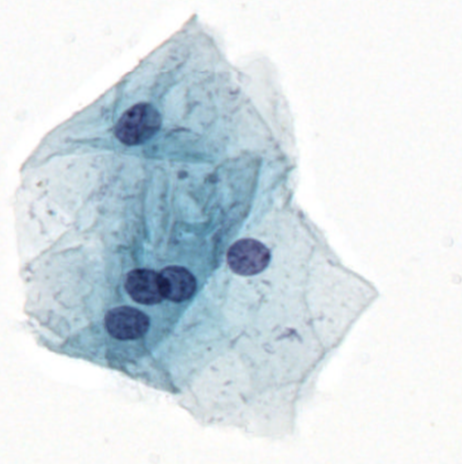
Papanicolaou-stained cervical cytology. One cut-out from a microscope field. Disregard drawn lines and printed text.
Finding: intermediate squamous cell(s)
Category: normal cellular component